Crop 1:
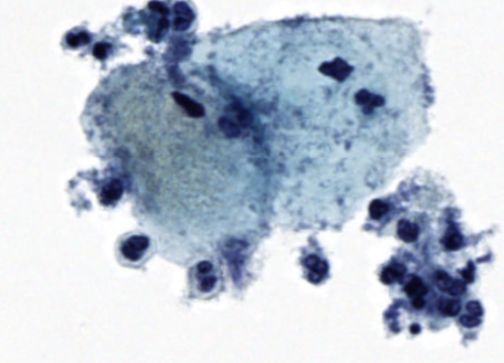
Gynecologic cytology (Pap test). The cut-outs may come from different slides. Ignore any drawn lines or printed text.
Shift in flora suggestive of bacterial vaginosis. Category: organism.
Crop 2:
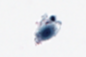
The finding here is basal cell(s).
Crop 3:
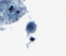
Trichomonas vaginalis. Category: organism.
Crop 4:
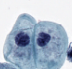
The finding here is ASC-US.
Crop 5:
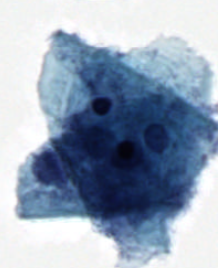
Interpretation: superficial squamous cell(s).